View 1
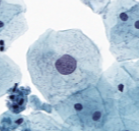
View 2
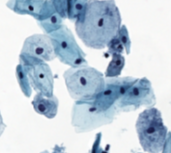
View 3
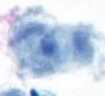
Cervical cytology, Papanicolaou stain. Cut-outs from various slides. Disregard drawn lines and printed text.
View 1: ASC-US
View 2: intermediate squamous cell(s)
View 3: Trichomonas vaginalis